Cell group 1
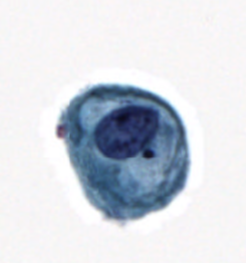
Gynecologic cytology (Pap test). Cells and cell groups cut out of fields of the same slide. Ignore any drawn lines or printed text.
This shows LSIL.
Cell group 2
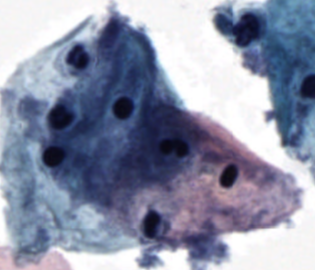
Gardnerella vaginalis.
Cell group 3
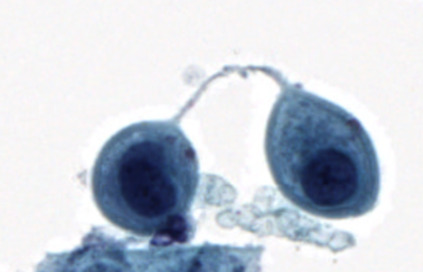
Interpretation: parabasal cell(s).
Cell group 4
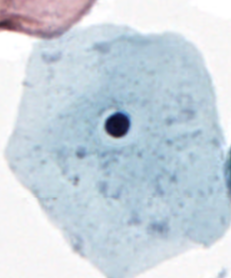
Interpretation: superficial squamous cell(s).
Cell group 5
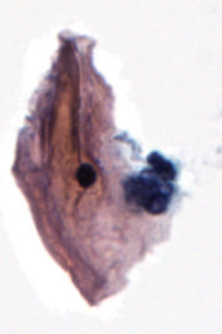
Seen here: superficial squamous cell(s) (category: normal cellular component).